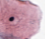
Pap test, light microscopy.
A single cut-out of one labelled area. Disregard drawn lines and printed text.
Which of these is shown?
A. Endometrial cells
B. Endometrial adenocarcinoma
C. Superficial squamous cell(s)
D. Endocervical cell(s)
C. Superficial squamous cell(s)